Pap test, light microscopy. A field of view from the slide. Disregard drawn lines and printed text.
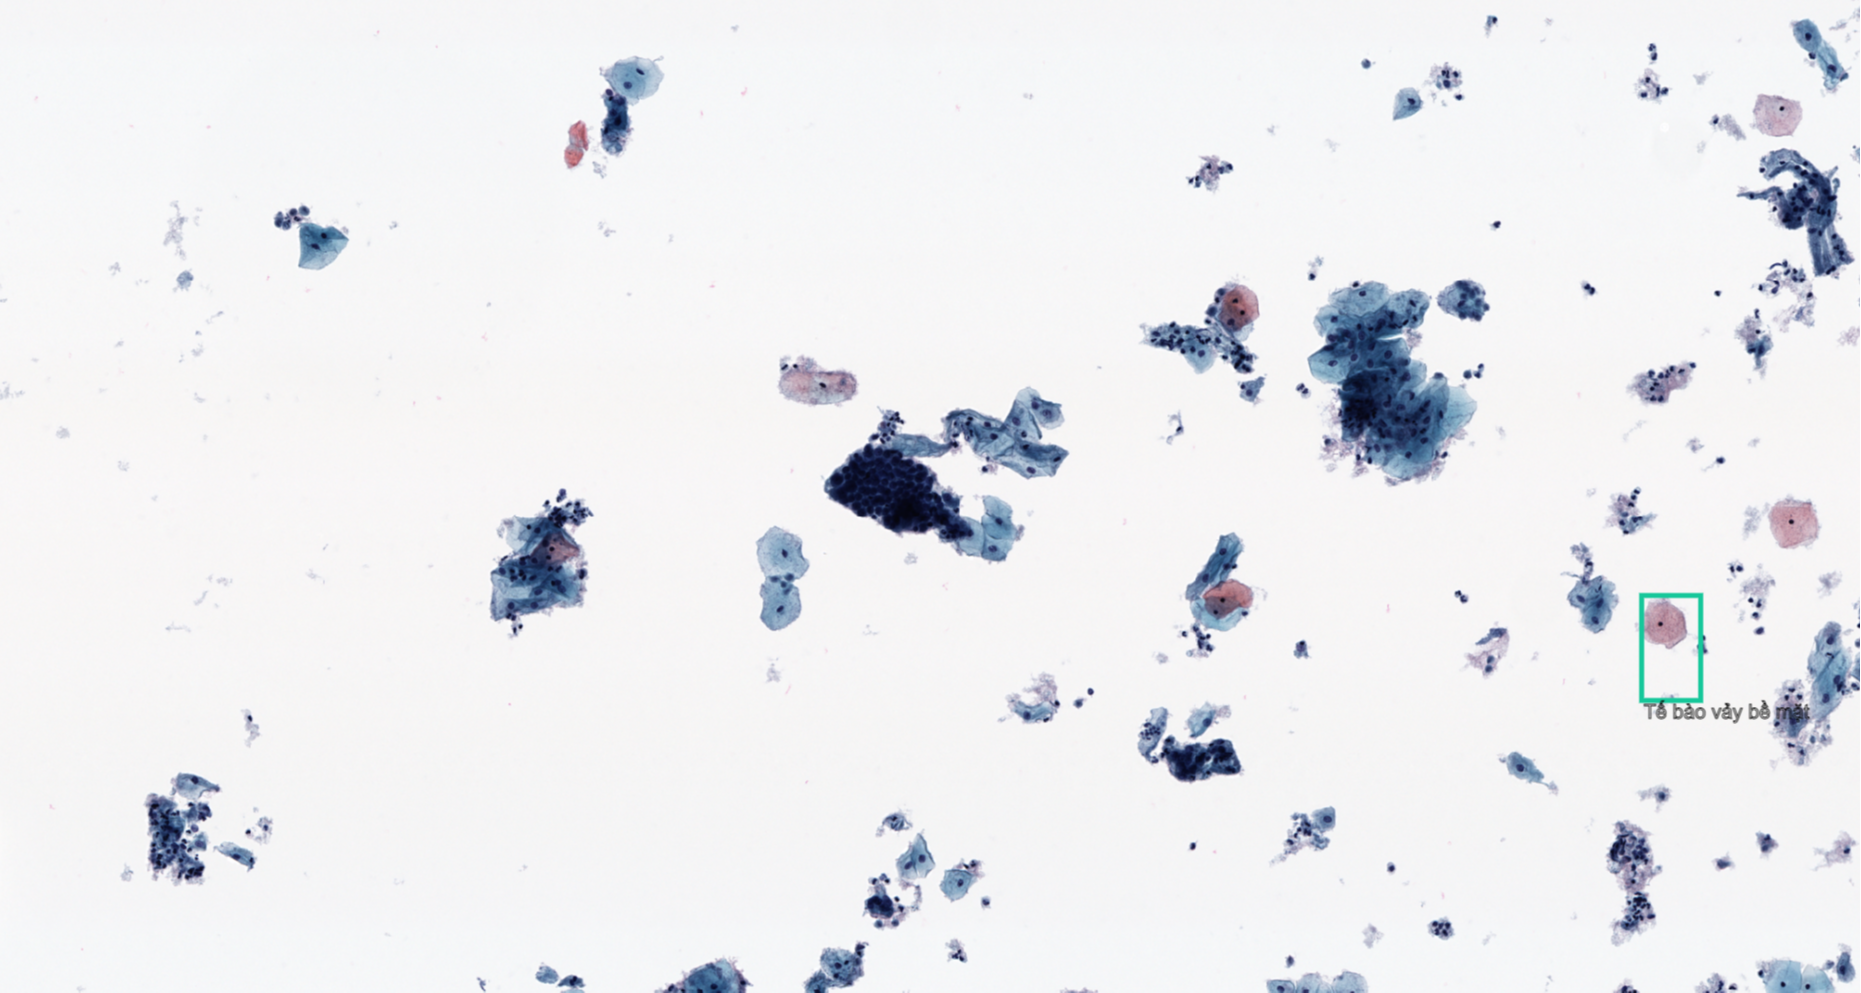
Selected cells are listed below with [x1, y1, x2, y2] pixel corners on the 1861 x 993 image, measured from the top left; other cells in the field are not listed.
1. Intermediate squamous cell(s): [732, 524, 809, 673]
2. Superficial squamous cell(s): [752, 331, 866, 434]
3. Trichomonas vaginalis: [1282, 626, 1331, 666]
4. Neutrophil(s): [1444, 574, 1490, 614]
5. Superficial squamous cell(s): [1642, 596, 1701, 701]
6. Superficial squamous cell(s): [1743, 62, 1824, 172]